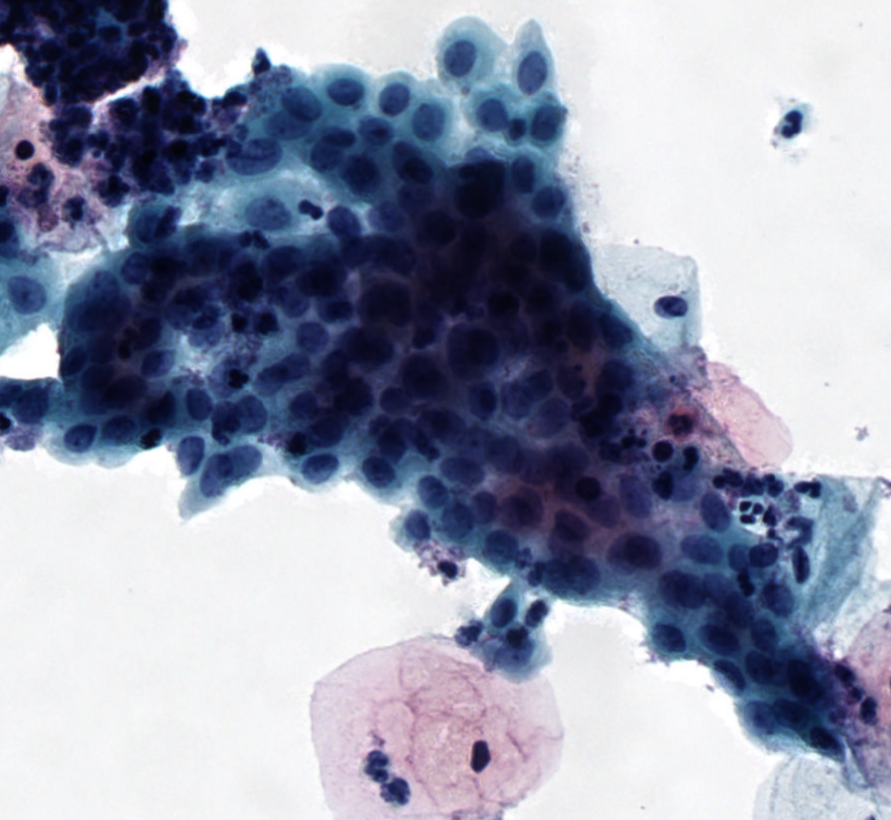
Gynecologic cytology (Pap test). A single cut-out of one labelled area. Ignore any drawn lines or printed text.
Interpretation: squamous metaplasia.